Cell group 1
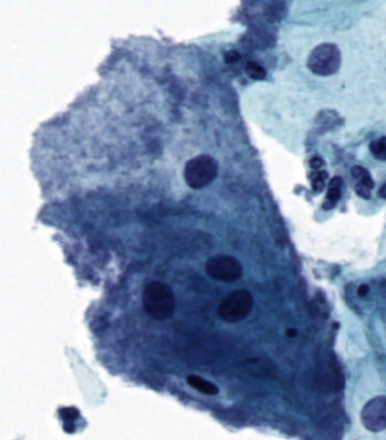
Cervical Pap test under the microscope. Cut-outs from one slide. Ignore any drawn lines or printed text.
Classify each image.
Seen here: shift in flora suggestive of bacterial vaginosis (category: organism).
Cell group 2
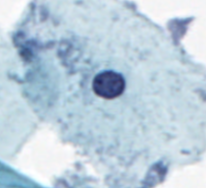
Intermediate squamous cell(s).
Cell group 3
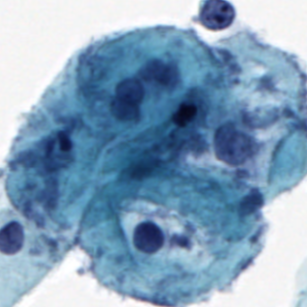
Shift in flora suggestive of bacterial vaginosis.
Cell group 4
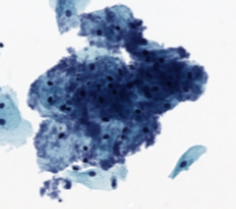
The finding here is shift in flora suggestive of bacterial vaginosis.
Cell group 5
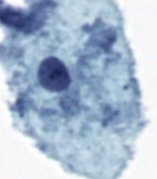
Read as intermediate squamous cell(s).
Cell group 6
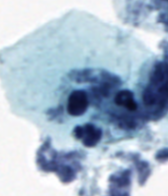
Interpretation: superficial squamous cell(s).